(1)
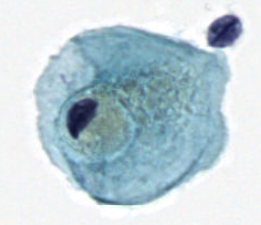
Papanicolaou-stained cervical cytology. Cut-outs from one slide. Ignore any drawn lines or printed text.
Intermediate squamous cell(s). Category: normal cellular component.
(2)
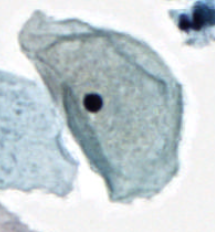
Intermediate squamous cell(s).
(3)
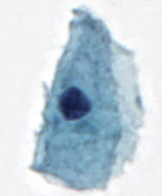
Intermediate squamous cell(s). Category: normal cellular component.
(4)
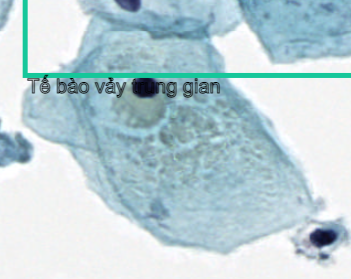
Interpretation: intermediate squamous cell(s).